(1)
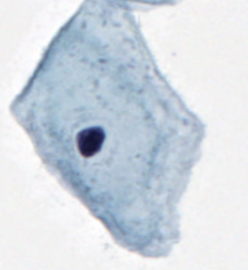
Papanicolaou-stained cervical cytology.
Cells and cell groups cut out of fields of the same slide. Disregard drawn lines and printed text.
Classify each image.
Superficial squamous cell(s).
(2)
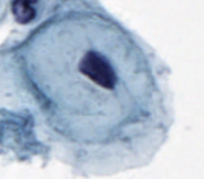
Read as intermediate squamous cell(s).
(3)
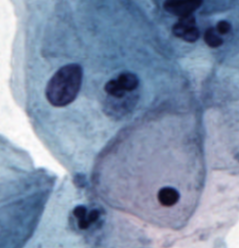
The finding here is intermediate squamous cell(s).
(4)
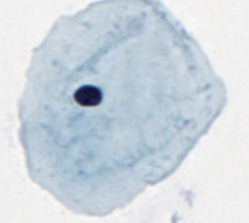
Superficial squamous cell(s).
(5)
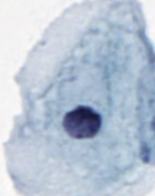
Intermediate squamous cell(s). Category: normal cellular component.